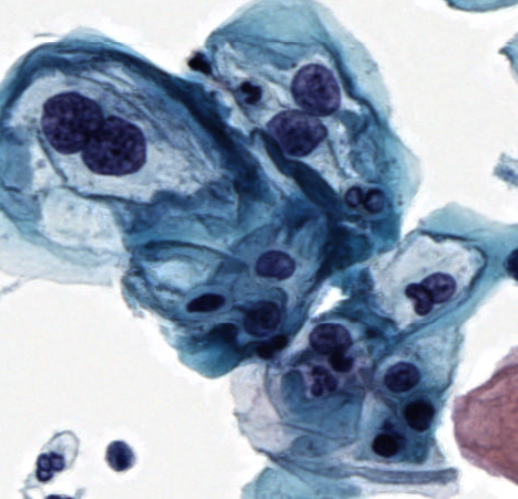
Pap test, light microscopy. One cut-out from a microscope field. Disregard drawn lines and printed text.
Low-grade squamous intraepithelial lesion (LSIL). Category: epithelial cell abnormality, squamous.